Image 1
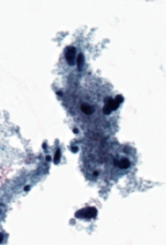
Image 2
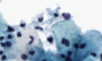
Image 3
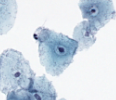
Gynecologic cytology (Pap test).
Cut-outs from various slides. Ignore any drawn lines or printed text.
Image 1: atypical endocervical cells, NOS
Image 2: neutrophil(s)
Image 3: squamous cell(s) with a perinuclear halo